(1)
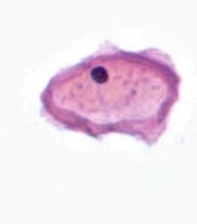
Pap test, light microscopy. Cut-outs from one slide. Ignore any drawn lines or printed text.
Seen here: superficial squamous cell(s) (category: normal cellular component).
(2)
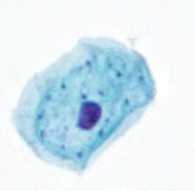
This shows intermediate squamous cell(s).
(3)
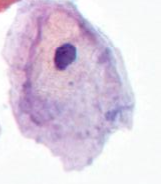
Superficial squamous cell(s).